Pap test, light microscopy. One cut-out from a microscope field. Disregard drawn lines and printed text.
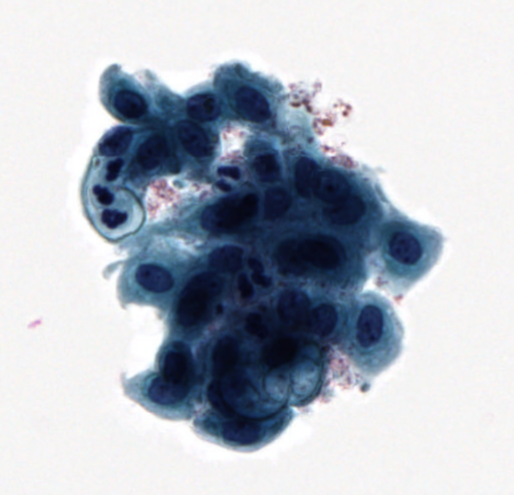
Interpretation: parabasal cell(s).